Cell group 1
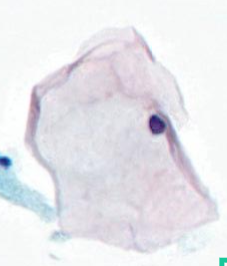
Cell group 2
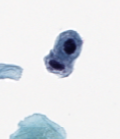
Papanicolaou-stained cervical cytology.
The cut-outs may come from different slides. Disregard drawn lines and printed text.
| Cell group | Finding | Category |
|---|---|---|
| 1 | superficial squamous cell(s) | normal cellular component |
| 2 | atypical squamous cells, cannot exclude HSIL (ASC-H) | epithelial cell abnormality, squamous |